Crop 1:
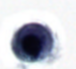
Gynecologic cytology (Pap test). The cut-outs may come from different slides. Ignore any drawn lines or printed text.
This shows lymphocyte(s).
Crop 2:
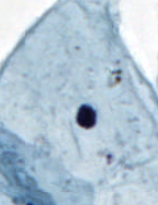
Superficial squamous cell(s). Category: normal cellular component.
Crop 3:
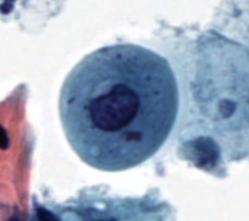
Seen here: ASC-US (category: epithelial cell abnormality, squamous).
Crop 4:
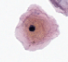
This shows superficial squamous cell(s).
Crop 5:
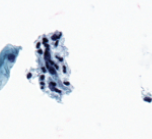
This shows neutrophil(s).
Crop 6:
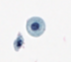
Seen here: parabasal cell(s) (category: normal cellular component).